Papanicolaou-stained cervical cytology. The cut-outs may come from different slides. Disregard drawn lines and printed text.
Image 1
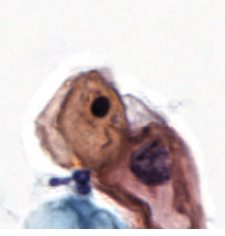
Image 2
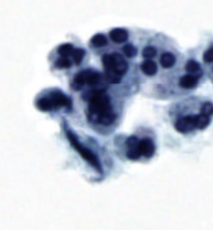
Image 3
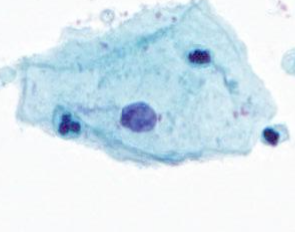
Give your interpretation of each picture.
Image 1: LSIL
Image 2: neutrophil(s)
Image 3: intermediate squamous cell(s)